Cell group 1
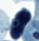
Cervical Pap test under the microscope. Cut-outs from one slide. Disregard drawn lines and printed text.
The finding here is atypical glandular cells, favor neoplastic.
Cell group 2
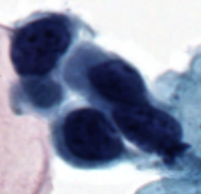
Seen here: atypical glandular cells, favor neoplastic (category: epithelial cell abnormality, glandular).
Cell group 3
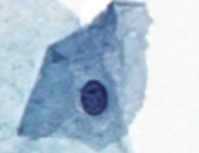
Intermediate squamous cell(s). Category: normal cellular component.
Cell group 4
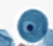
Squamous metaplasia. Category: non-neoplastic finding.
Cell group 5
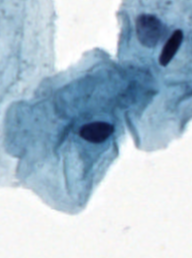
Read as intermediate squamous cell(s).